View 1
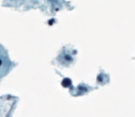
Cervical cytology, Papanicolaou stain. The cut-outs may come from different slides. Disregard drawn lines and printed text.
{"finding": "Trichomonas vaginalis", "category": "organism"}
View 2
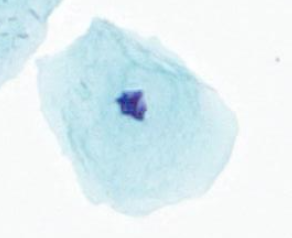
{"finding": "superficial squamous cell(s)", "category": "normal cellular component"}
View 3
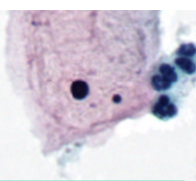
{"finding": "superficial squamous cell(s)", "category": "normal cellular component"}
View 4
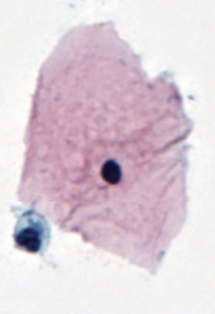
{"finding": "superficial squamous cell(s)", "category": "normal cellular component"}